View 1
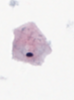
Cervical Pap test under the microscope.
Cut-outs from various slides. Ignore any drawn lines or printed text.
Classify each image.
Superficial squamous cell(s). Category: normal cellular component.
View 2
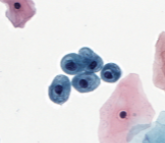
Parabasal cell(s). Category: normal cellular component.
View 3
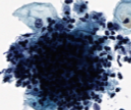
Interpretation: polymorphonuclear neutrophil(s).
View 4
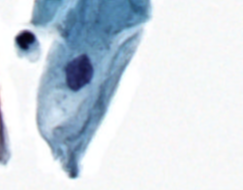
The finding here is intermediate squamous cell(s).
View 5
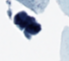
Endocervical glandular cell(s).
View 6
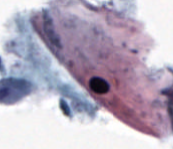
This shows superficial squamous cell(s).